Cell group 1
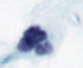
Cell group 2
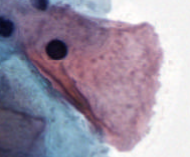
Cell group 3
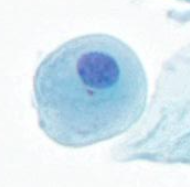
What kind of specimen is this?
Papanicolaou-stained cervical cytology.
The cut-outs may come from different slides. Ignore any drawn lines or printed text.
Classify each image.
Cell group 1: polymorphonuclear neutrophil(s)
Cell group 2: superficial squamous cell(s)
Cell group 3: intermediate squamous cell(s)